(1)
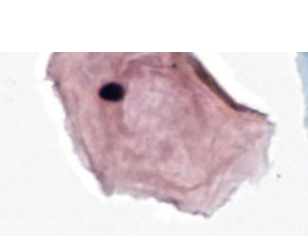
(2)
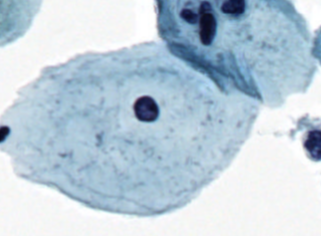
Pap test, light microscopy.
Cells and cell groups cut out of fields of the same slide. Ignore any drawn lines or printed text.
Image 1: superficial squamous cell(s)
Image 2: intermediate squamous cell(s)